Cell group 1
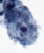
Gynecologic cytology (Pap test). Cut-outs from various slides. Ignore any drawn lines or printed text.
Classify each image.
Seen here: Gardnerella vaginalis (category: organism).
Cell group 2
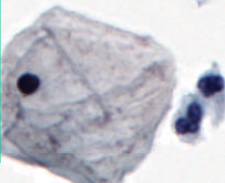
Seen here: superficial squamous cell(s) (category: normal cellular component).
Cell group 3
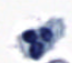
The finding here is polymorphonuclear neutrophil(s).
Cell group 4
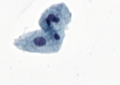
Interpretation: parabasal cell(s).